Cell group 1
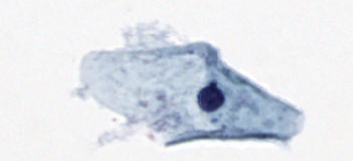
Gynecologic cytology (Pap test).
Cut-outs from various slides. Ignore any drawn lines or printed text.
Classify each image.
Interpretation: intermediate squamous cell(s).
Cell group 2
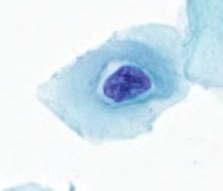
Seen here: atypical squamous cells of undetermined significance (ASC-US) (category: epithelial cell abnormality, squamous).
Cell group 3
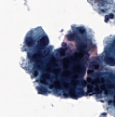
Read as atypical squamous cells of undetermined significance (ASC-US).
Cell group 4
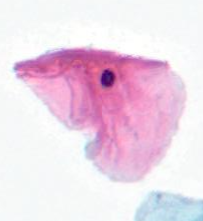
Superficial squamous cell(s). Category: normal cellular component.
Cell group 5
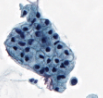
Read as endocervical glandular cell(s).
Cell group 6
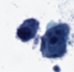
ASC-H.
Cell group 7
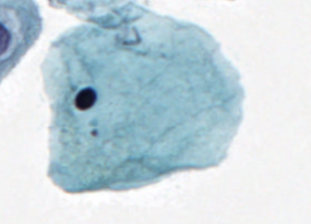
Superficial squamous cell(s). Category: normal cellular component.
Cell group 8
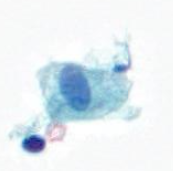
Interpretation: squamous metaplasia.